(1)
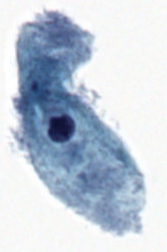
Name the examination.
Pap test, light microscopy.
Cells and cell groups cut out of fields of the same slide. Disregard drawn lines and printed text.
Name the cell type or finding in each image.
Read as intermediate squamous cell(s).
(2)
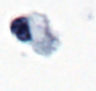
Interpretation: polymorphonuclear neutrophil(s).
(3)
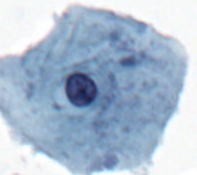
Intermediate squamous cell(s). Category: normal cellular component.
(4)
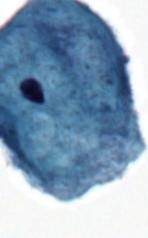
Superficial squamous cell(s).
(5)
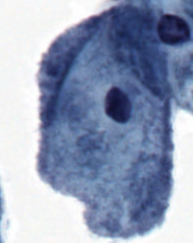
Interpretation: shift in flora suggestive of bacterial vaginosis.